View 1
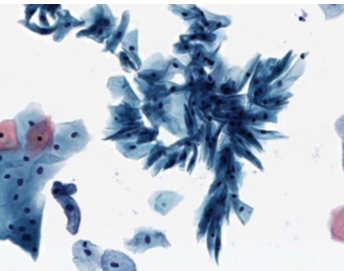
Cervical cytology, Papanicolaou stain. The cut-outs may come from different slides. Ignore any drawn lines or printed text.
This shows Candida spp.
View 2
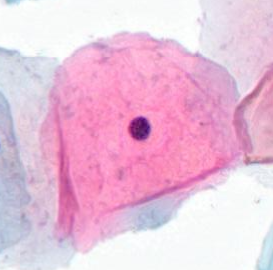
Superficial squamous cell(s).
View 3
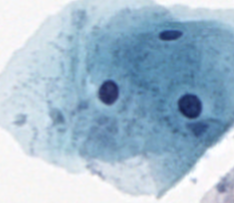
Intermediate squamous cell(s).